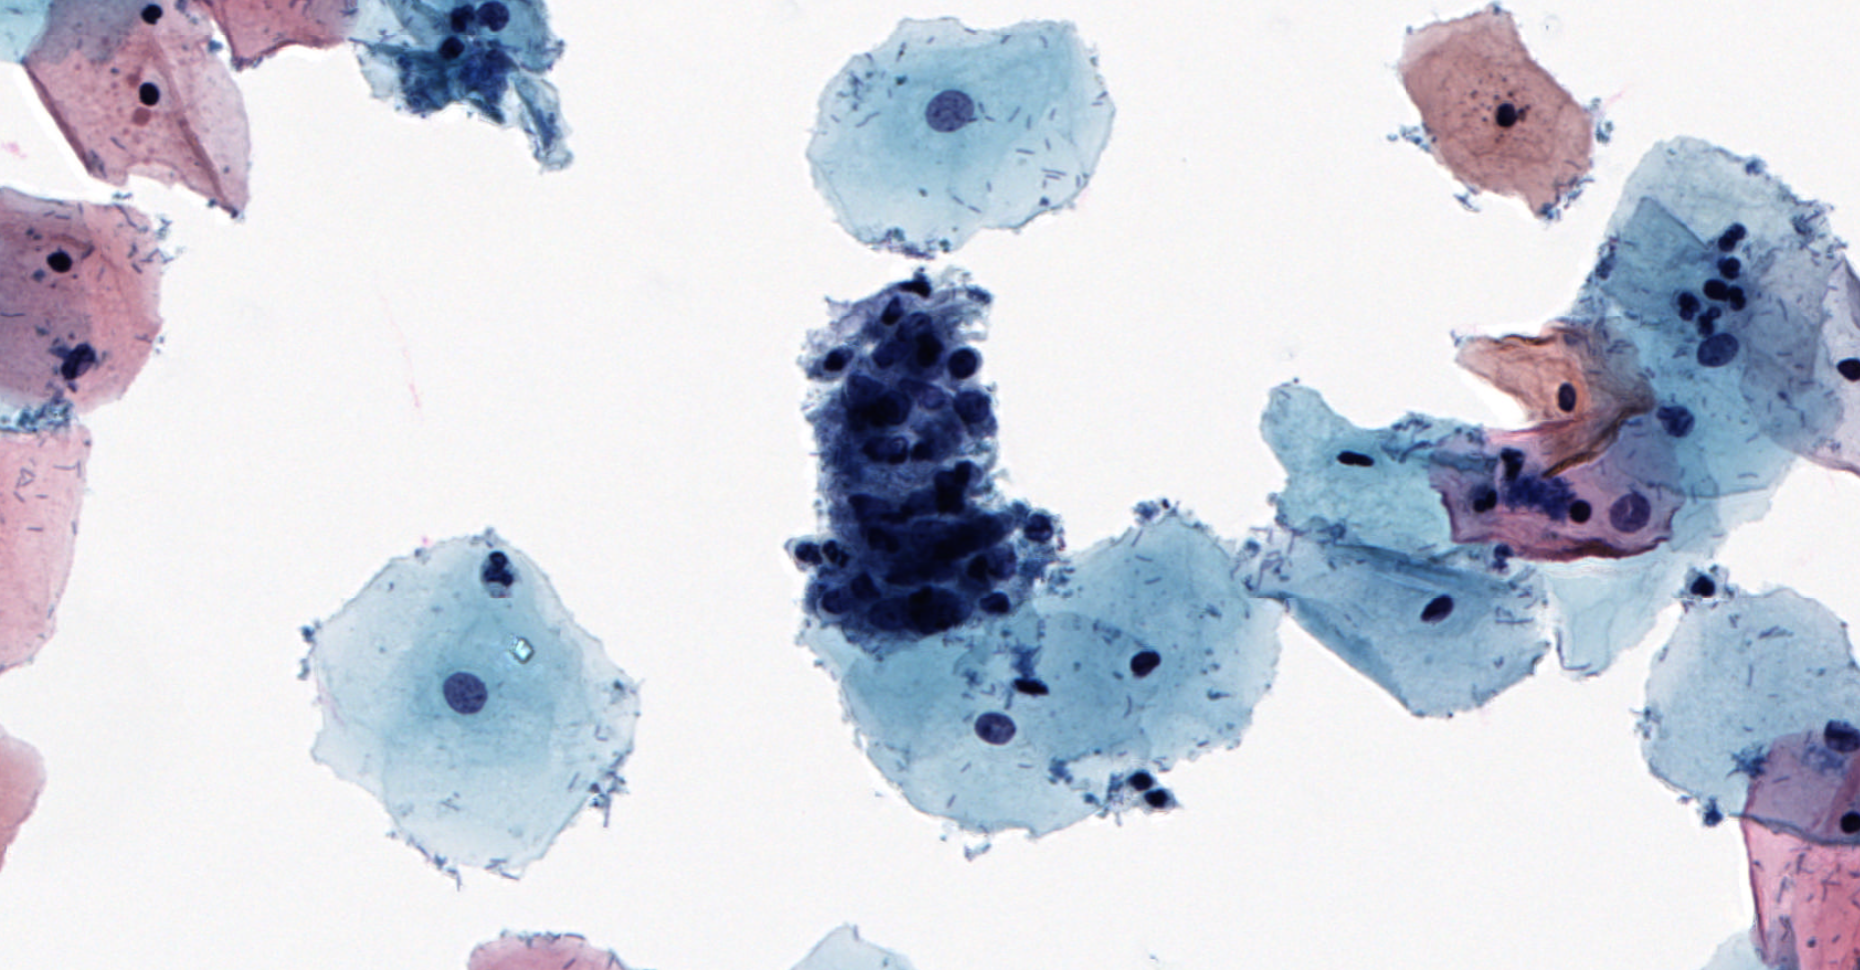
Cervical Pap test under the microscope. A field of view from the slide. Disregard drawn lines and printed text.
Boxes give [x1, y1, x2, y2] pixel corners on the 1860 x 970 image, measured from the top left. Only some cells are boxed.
1. Superficial squamous cell(s): [0, 0, 319, 418]
2. Intermediate squamous cell(s): [312, 501, 693, 895]
3. Intermediate squamous cell(s): [784, 10, 1160, 254]
4. Superficial squamous cell(s): [1381, 1, 1604, 235]
5. Superficial squamous cell(s): [1724, 733, 1860, 965]